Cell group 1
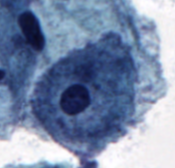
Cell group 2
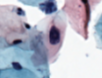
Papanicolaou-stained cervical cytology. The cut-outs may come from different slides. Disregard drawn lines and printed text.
Cell group 1: squamous metaplasia
Cell group 2: LSIL